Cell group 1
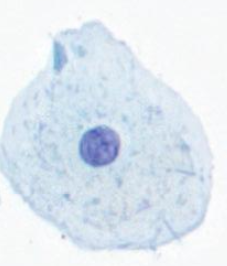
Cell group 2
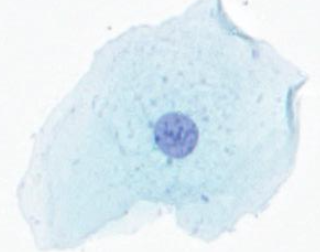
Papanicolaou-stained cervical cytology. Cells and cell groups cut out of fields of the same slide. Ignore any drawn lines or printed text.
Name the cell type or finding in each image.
Cell group 1: intermediate squamous cell(s)
Cell group 2: intermediate squamous cell(s)